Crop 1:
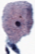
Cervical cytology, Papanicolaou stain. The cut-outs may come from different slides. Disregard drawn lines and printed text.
Seen here: Gardnerella vaginalis (shift in flora suggestive of bacterial vaginosis) (category: organism).
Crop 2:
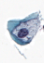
Read as LSIL.
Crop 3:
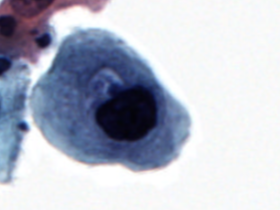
High-grade squamous intraepithelial lesion (HSIL).
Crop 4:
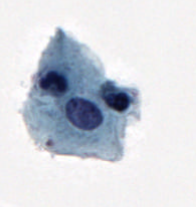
The finding here is intermediate squamous cell(s).
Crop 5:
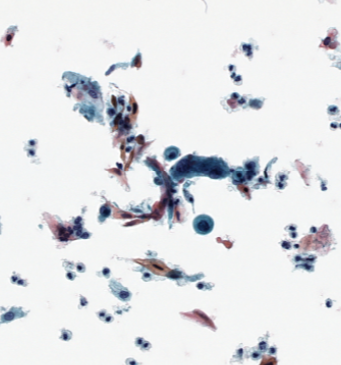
Interpretation: squamous cell carcinoma (SCC).